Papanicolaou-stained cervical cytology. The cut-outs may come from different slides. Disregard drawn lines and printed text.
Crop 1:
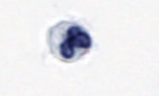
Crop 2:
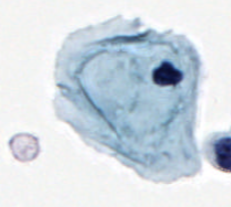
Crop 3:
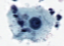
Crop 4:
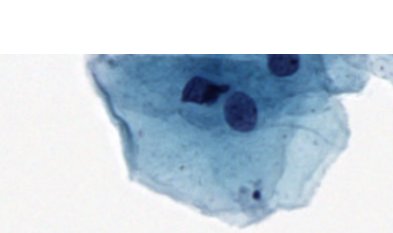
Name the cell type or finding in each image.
Crop 1: neutrophil(s)
Crop 2: superficial squamous cell(s)
Crop 3: parabasal cell(s)
Crop 4: intermediate squamous cell(s)